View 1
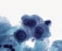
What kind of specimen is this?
Cervical Pap test under the microscope.
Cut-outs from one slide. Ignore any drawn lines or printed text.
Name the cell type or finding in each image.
HSIL.
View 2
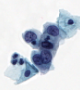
Read as HSIL.
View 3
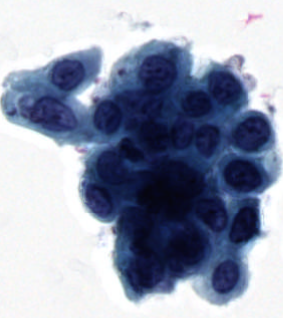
This shows HSIL.
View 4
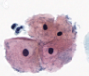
Interpretation: superficial squamous cell(s).
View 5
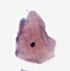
Superficial squamous cell(s). Category: normal cellular component.
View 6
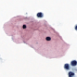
Seen here: superficial squamous cell(s) (category: normal cellular component).